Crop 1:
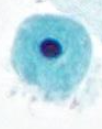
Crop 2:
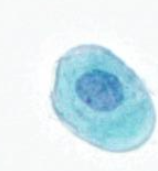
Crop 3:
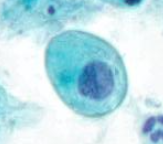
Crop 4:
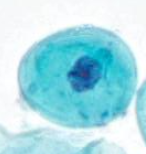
Gynecologic cytology (Pap test).
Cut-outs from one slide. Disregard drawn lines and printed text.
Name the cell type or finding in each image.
Crop 1: squamous metaplasia
Crop 2: squamous metaplasia
Crop 3: squamous metaplasia
Crop 4: squamous metaplasia